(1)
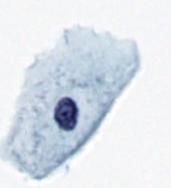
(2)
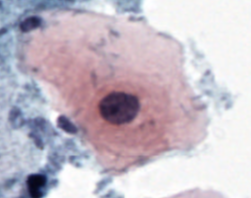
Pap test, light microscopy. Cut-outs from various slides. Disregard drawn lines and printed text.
{"image_1": "intermediate squamous cell(s)", "image_2": "superficial squamous cell(s)"}